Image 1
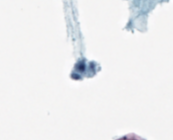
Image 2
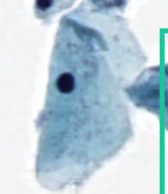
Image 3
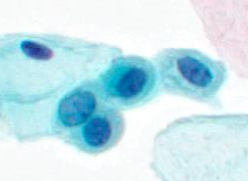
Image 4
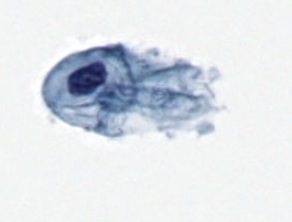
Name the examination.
Gynecologic cytology (Pap test).
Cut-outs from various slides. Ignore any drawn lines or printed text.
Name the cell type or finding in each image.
Image 1: Trichomonas vaginalis
Image 2: superficial squamous cell(s)
Image 3: squamous metaplasia
Image 4: ASC-US